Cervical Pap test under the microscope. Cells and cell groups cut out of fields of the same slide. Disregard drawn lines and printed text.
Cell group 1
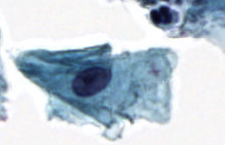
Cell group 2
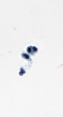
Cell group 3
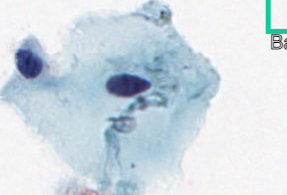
Cell group 1: intermediate squamous cell(s)
Cell group 2: polymorphonuclear neutrophil(s)
Cell group 3: intermediate squamous cell(s)